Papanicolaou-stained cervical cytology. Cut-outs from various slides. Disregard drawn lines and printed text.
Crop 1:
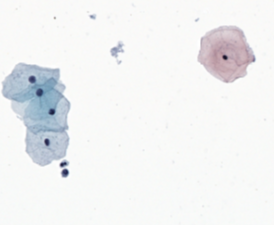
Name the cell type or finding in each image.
Seen here: superficial squamous cell(s) (category: normal cellular component).
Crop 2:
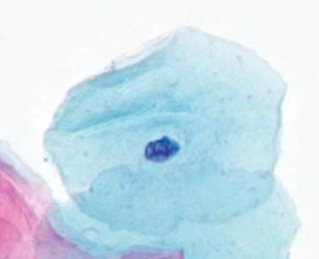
Intermediate squamous cell(s). Category: normal cellular component.
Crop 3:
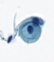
Read as parabasal cell(s).
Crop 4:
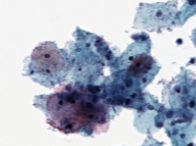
Gardnerella vaginalis. Category: organism.
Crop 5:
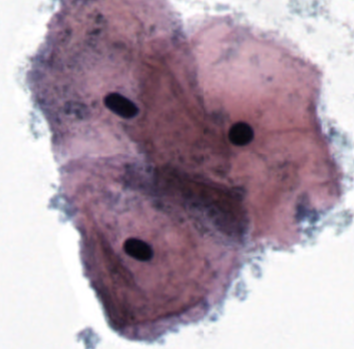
Superficial squamous cell(s).
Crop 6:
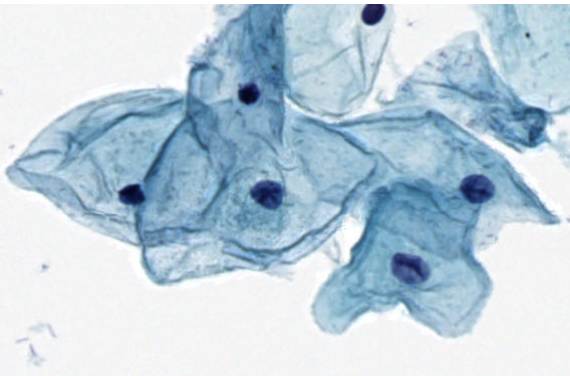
This shows intermediate squamous cell(s).
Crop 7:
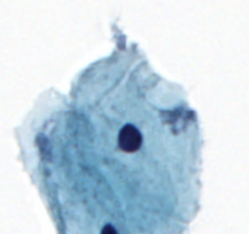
Interpretation: superficial squamous cell(s).
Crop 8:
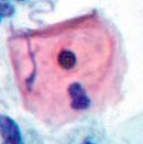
Read as superficial squamous cell(s).